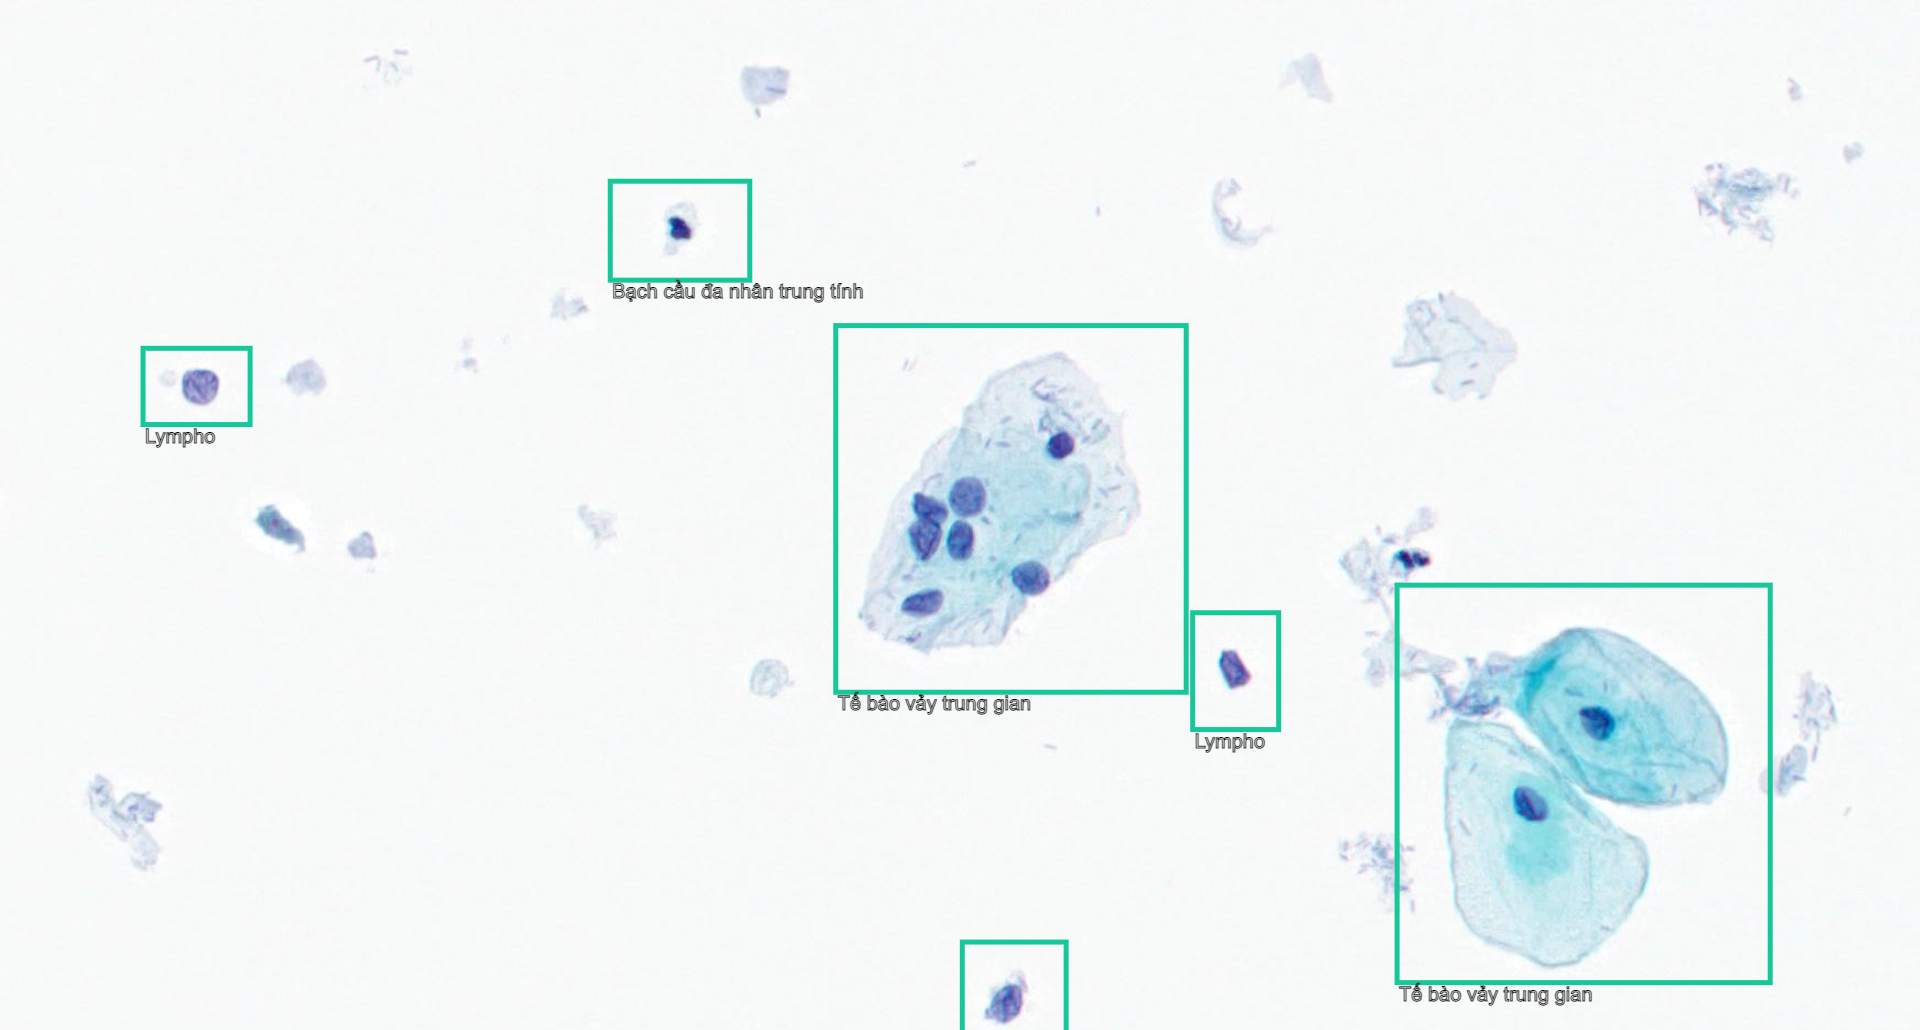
Cervical cytology, Papanicolaou stain.
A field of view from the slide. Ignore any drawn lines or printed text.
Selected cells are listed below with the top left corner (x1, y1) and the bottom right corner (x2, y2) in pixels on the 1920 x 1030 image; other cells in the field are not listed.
1. Lymphocyte(s): x1=143, y1=348, x2=250, y2=425
2. Polymorphonuclear neutrophil(s): x1=610, y1=181, x2=750, y2=280
3. Intermediate squamous cell(s): x1=836, y1=326, x2=1186, y2=692
4. Lymphocyte(s): x1=962, y1=942, x2=1066, y2=1030
5. Lymphocyte(s): x1=1193, y1=613, x2=1279, y2=730
6. Polymorphonuclear neutrophil(s): x1=1357, y1=519, x2=1447, y2=603
7. Intermediate squamous cell(s): x1=1397, y1=585, x2=1770, y2=983